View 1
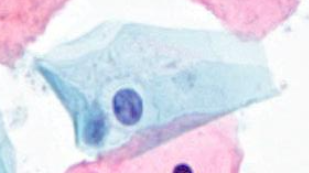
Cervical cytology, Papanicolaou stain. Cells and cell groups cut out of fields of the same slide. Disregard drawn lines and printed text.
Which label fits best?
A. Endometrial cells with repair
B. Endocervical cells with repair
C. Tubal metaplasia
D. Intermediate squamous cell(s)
D. Intermediate squamous cell(s)
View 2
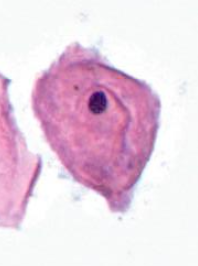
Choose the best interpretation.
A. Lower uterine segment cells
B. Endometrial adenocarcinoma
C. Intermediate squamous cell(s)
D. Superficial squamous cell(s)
D. Superficial squamous cell(s)